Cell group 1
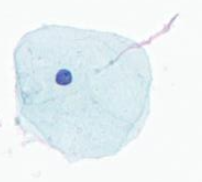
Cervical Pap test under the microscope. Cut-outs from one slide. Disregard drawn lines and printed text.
Finding: intermediate squamous cell(s)
Category: normal cellular component
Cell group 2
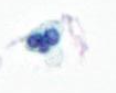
Finding: neutrophil(s)
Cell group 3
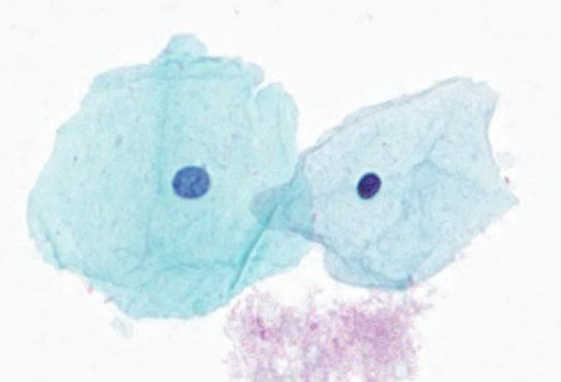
Finding: intermediate squamous cell(s)
Category: normal cellular component
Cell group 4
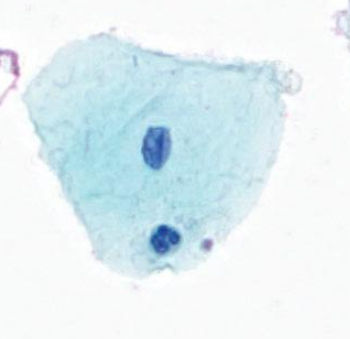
Finding: intermediate squamous cell(s)
Category: normal cellular component